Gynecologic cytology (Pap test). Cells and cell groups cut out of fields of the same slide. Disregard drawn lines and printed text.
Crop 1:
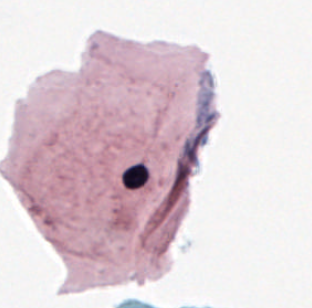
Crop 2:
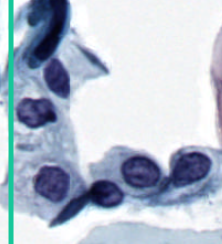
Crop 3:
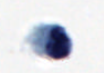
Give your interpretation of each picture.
Crop 1: superficial squamous cell(s)
Crop 2: HSIL
Crop 3: neutrophil(s)